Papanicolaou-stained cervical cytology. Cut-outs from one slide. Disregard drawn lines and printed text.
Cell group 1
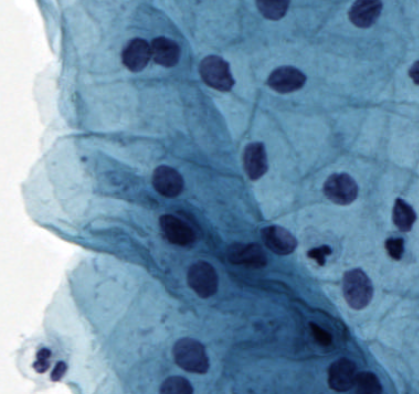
The finding here is intermediate squamous cell(s).
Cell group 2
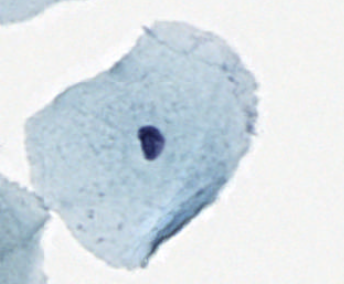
Read as intermediate squamous cell(s).
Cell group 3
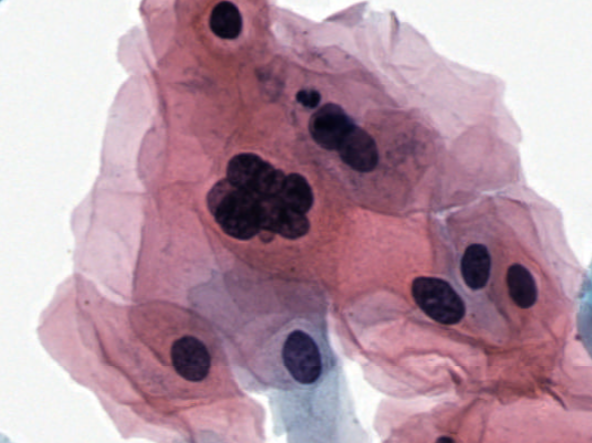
Seen here: ASC-US (category: epithelial cell abnormality, squamous).